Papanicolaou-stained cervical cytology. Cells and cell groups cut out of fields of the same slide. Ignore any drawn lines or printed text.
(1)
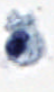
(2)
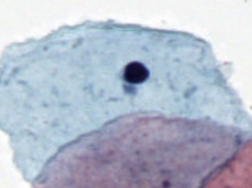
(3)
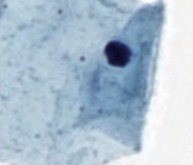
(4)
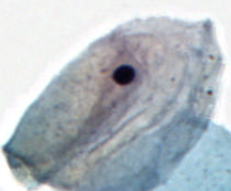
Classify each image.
Image 1: neutrophil(s)
Image 2: superficial squamous cell(s)
Image 3: intermediate squamous cell(s)
Image 4: superficial squamous cell(s)